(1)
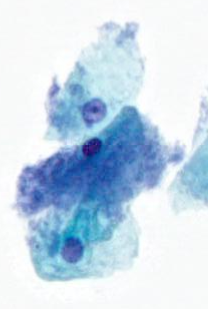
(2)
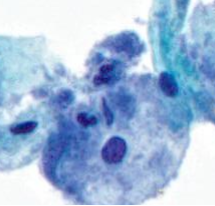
Cervical cytology, Papanicolaou stain.
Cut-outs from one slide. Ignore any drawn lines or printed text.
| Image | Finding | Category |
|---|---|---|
| 1 | Gardnerella vaginalis (shift in flora suggestive of bacterial vaginosis) | organism |
| 2 | Gardnerella vaginalis (shift in flora suggestive of bacterial vaginosis) | organism |